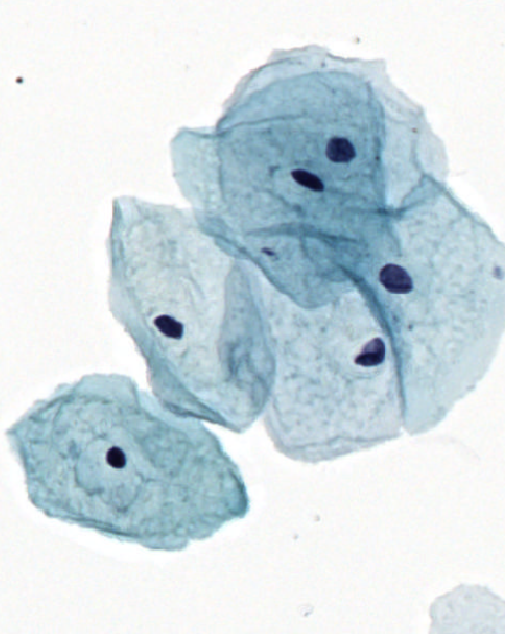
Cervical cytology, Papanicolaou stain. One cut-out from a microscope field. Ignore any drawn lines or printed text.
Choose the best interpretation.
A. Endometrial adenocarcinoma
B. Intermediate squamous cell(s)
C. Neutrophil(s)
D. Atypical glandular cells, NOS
B. Intermediate squamous cell(s)